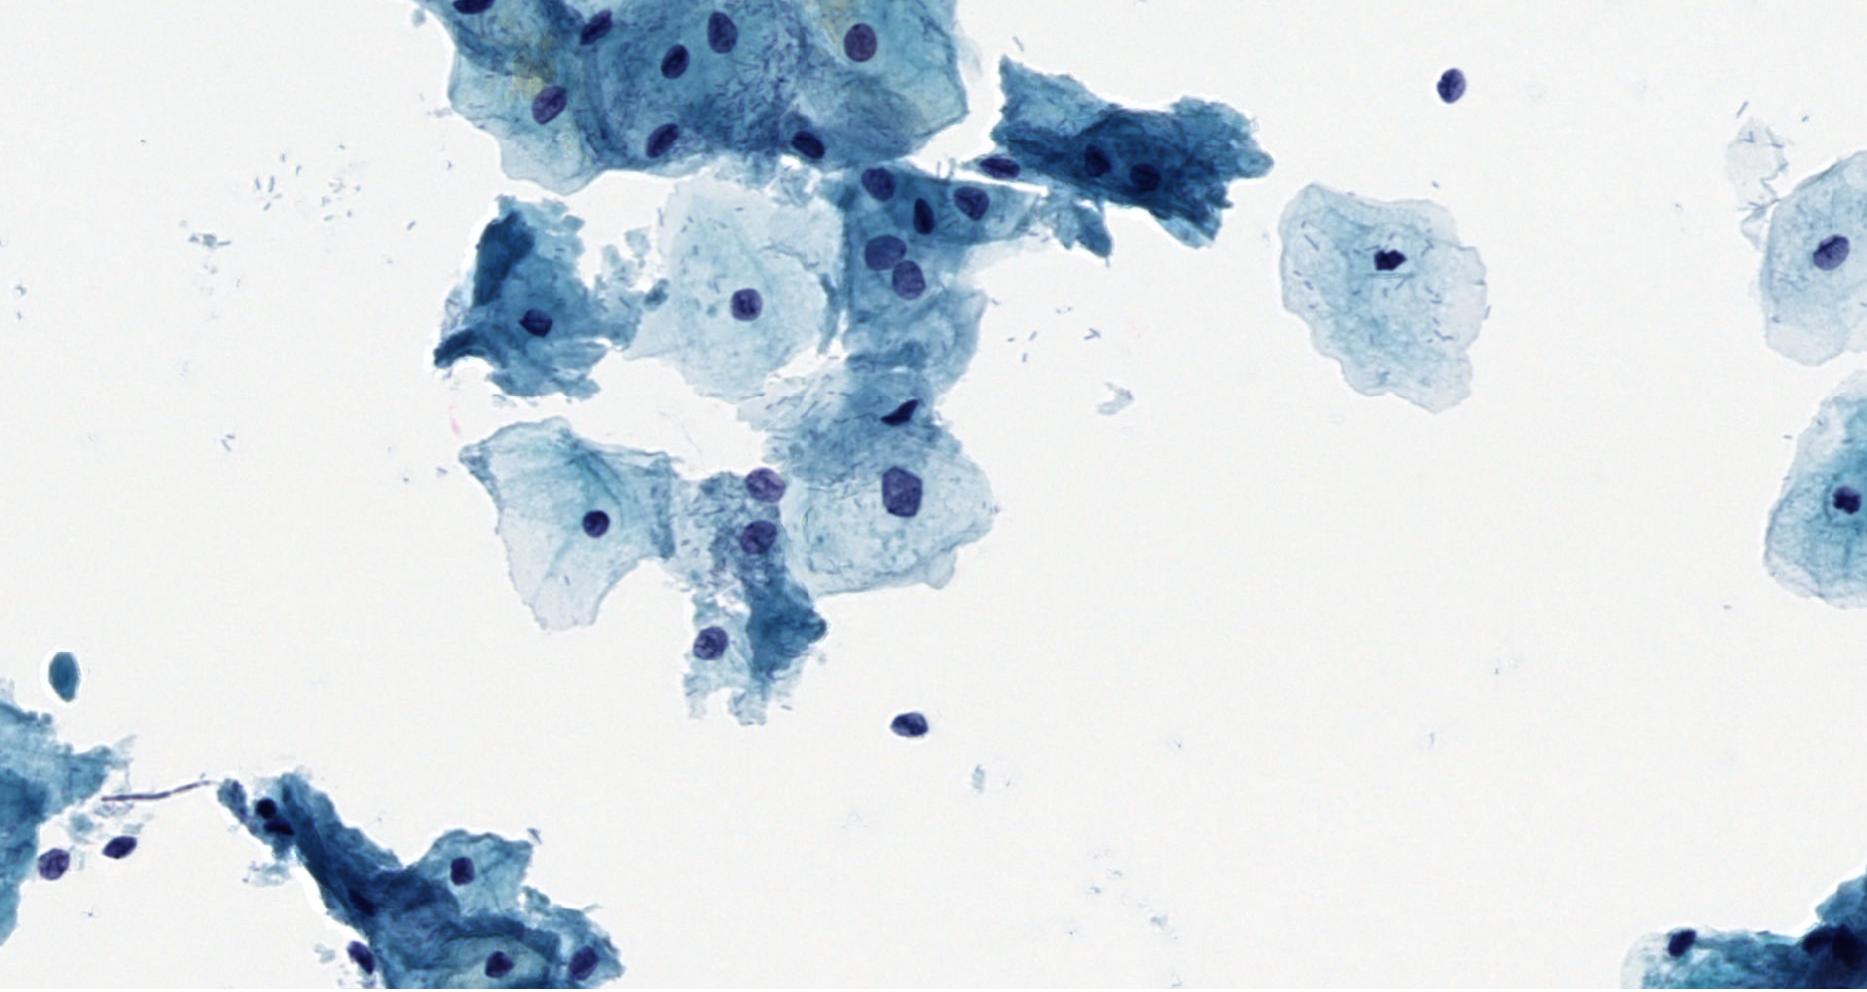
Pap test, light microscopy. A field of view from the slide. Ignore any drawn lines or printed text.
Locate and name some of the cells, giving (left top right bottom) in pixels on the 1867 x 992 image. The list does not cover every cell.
- (64 732 298 856): fungal organisms morphologically consistent with Candida spp.
- (435 382 715 654): intermediate squamous cell(s)
- (1248 130 1539 429): superficial squamous cell(s)